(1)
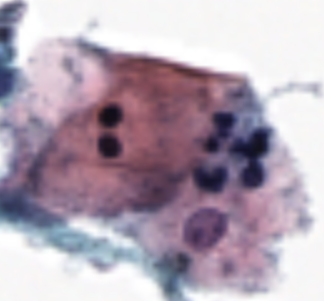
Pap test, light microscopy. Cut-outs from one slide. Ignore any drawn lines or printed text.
Finding: superficial squamous cell(s)
Category: normal cellular component
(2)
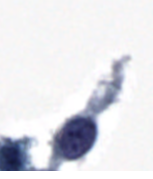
Finding: endocervical glandular cell(s)
Category: normal cellular component
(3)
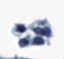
Finding: endocervical glandular cell(s)
Category: normal cellular component
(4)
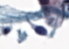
Finding: endocervical glandular cell(s)
Category: normal cellular component
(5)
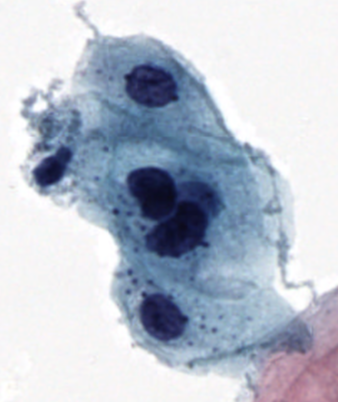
Finding: LSIL
Category: epithelial cell abnormality, squamous